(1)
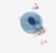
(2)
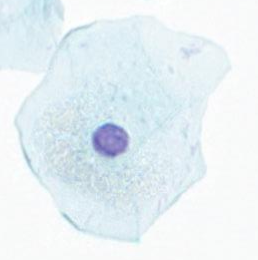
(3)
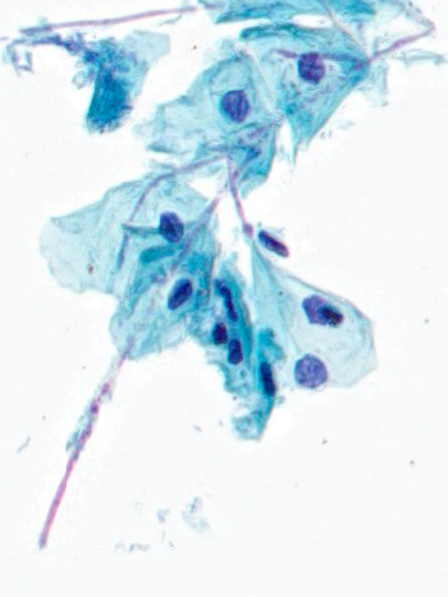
Cervical cytology, Papanicolaou stain.
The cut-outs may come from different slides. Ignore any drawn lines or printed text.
Image 1: parabasal cell(s)
Image 2: ASC-US
Image 3: Candida spp.